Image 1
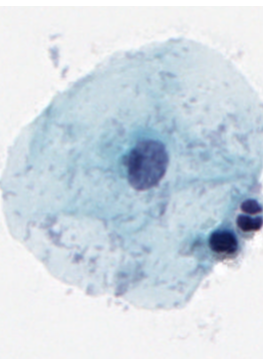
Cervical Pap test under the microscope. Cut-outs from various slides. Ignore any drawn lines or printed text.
Finding: intermediate squamous cell(s)
Category: normal cellular component
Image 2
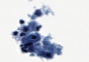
Finding: neutrophil(s)
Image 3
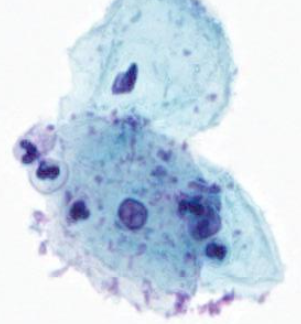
Finding: Gardnerella vaginalis (shift in flora suggestive of bacterial vaginosis)
Category: organism
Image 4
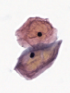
Finding: superficial squamous cell(s)
Category: normal cellular component
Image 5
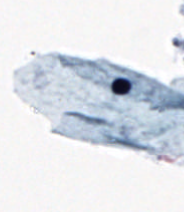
Finding: intermediate squamous cell(s)
Category: normal cellular component
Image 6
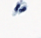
Finding: neutrophil(s)